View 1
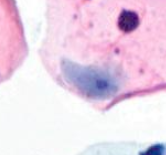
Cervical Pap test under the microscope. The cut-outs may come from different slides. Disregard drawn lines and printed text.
{"finding": "Trichomonas vaginalis", "category": "organism"}
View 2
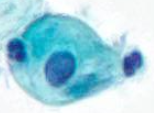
{"finding": "squamous metaplasia", "category": "non-neoplastic finding"}
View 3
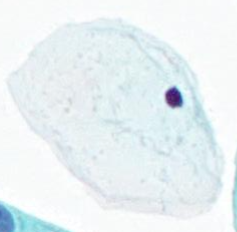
{"finding": "superficial squamous cell(s)", "category": "normal cellular component"}
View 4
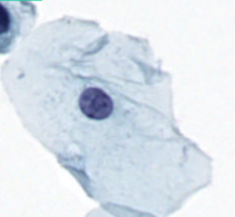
{"finding": "intermediate squamous cell(s)", "category": "normal cellular component"}
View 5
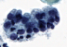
{"finding": "endocervical cell(s)", "category": "normal cellular component"}